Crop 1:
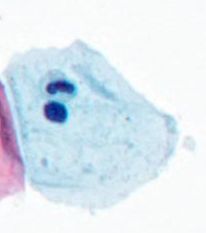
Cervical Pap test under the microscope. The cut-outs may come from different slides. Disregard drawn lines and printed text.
Finding: intermediate squamous cell(s)
Category: normal cellular component
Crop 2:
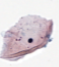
Finding: superficial squamous cell(s)
Category: normal cellular component
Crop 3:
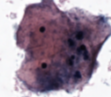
Finding: shift in flora suggestive of bacterial vaginosis
Category: organism
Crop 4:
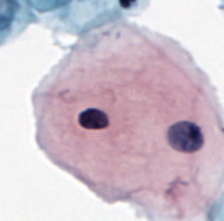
Finding: superficial squamous cell(s)
Category: normal cellular component
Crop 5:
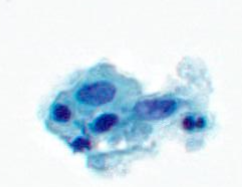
Finding: squamous metaplasia
Category: non-neoplastic finding
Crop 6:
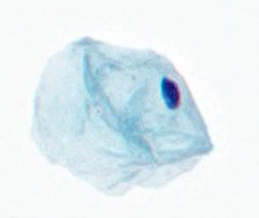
Finding: superficial squamous cell(s)
Category: normal cellular component